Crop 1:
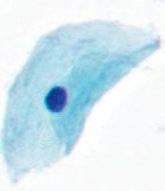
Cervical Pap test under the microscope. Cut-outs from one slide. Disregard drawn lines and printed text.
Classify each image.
Read as intermediate squamous cell(s).
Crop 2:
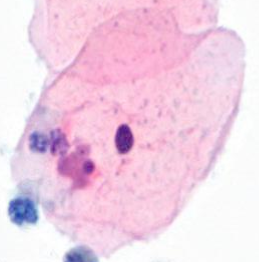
The finding here is superficial squamous cell(s).
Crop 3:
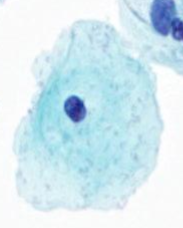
Seen here: intermediate squamous cell(s) (category: normal cellular component).
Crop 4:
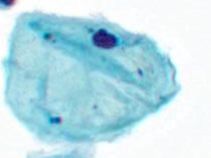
Read as intermediate squamous cell(s).
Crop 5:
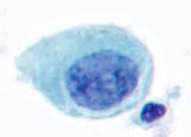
Seen here: atypical squamous cells, cannot exclude HSIL (ASC-H) (category: epithelial cell abnormality, squamous).
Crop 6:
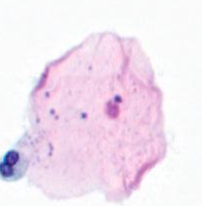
Superficial squamous cell(s).
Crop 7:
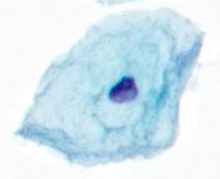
Intermediate squamous cell(s). Category: normal cellular component.
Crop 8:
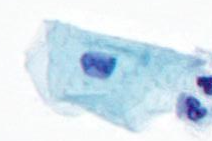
This shows intermediate squamous cell(s).